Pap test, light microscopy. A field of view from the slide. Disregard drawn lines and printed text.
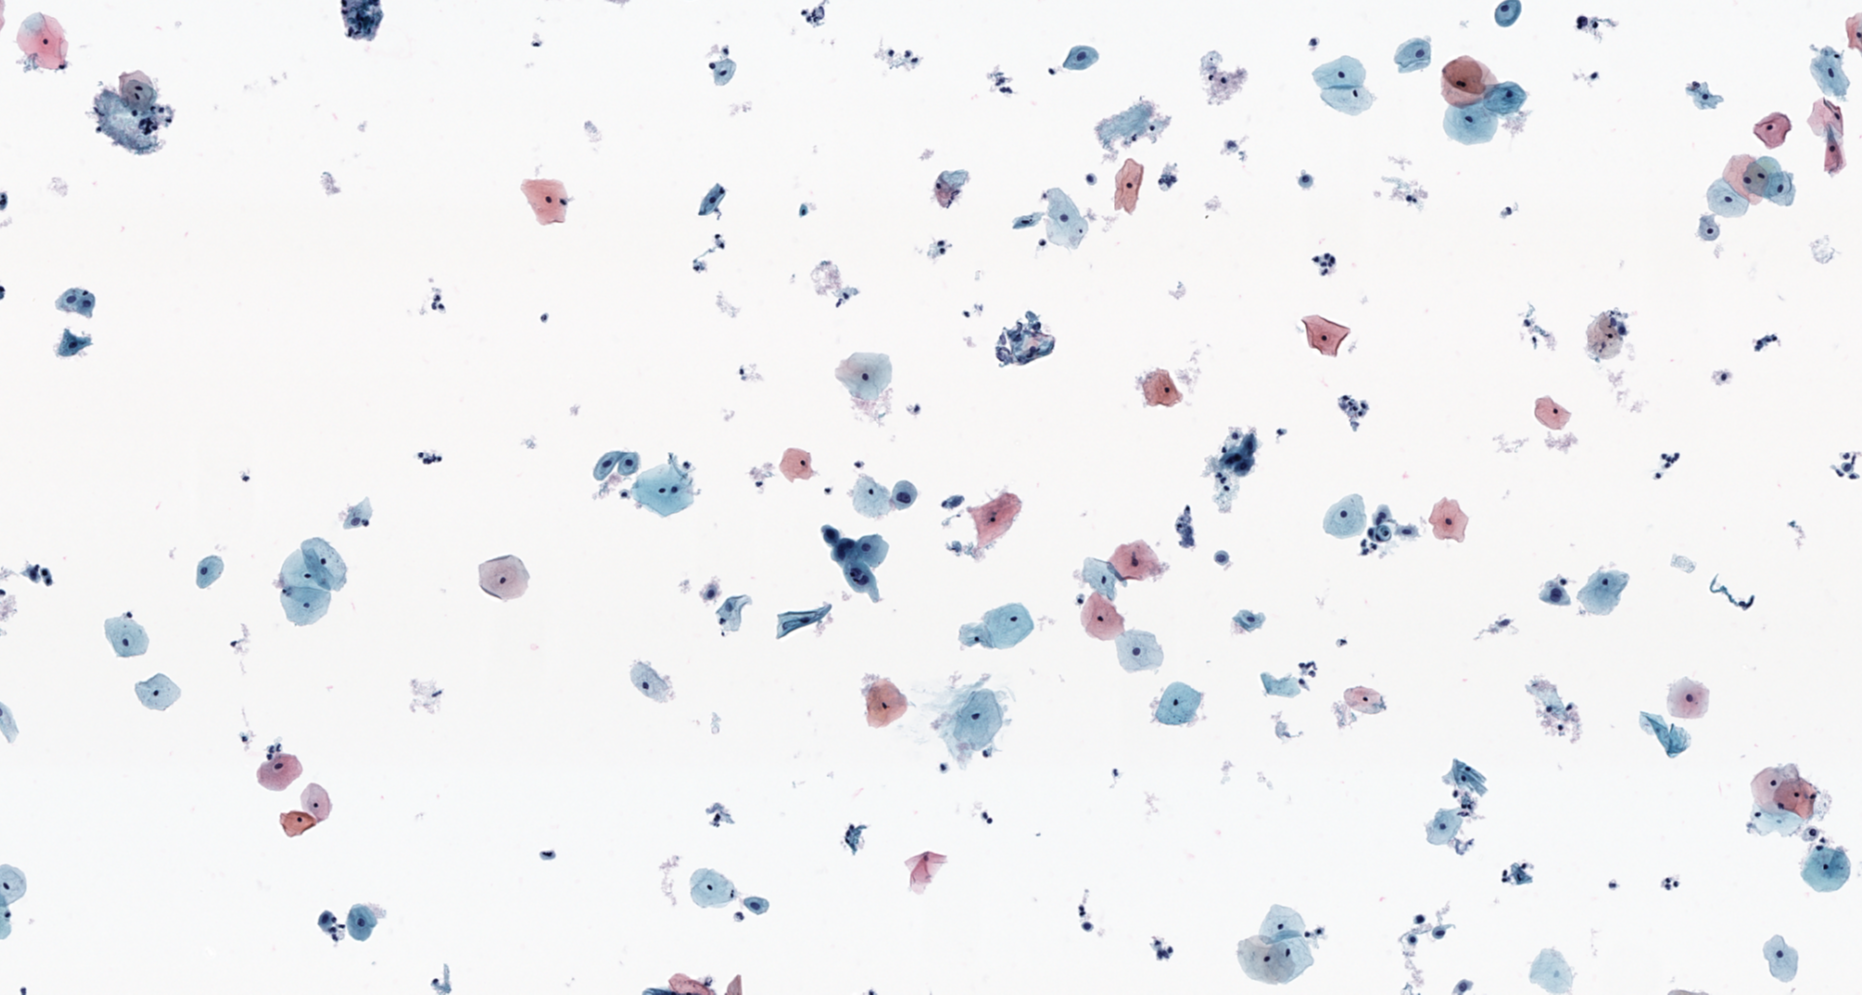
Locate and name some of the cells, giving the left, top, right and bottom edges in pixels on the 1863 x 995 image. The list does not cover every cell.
1. Intermediate squamous cell(s): left=179, top=473, right=445, bottom=656
2. Superficial squamous cell(s): left=181, top=689, right=419, bottom=864
3. ASC-US: left=836, top=443, right=978, bottom=554
4. Parabasal cell(s): left=1181, top=394, right=1315, bottom=516
5. Superficial squamous cell(s): left=1395, top=456, right=1507, bottom=580